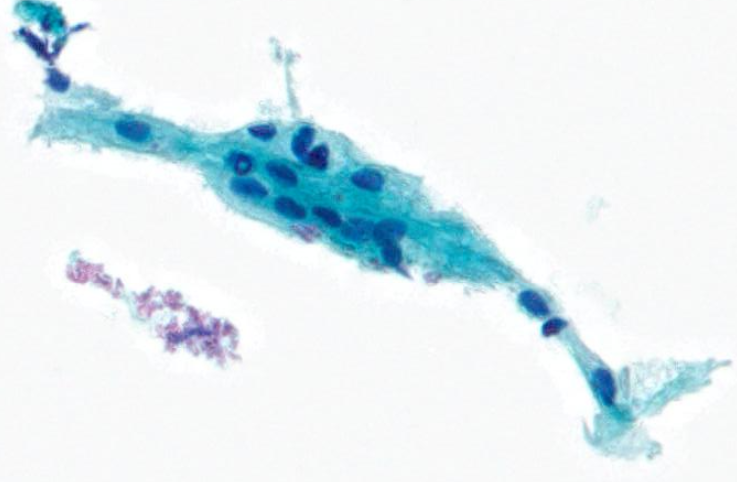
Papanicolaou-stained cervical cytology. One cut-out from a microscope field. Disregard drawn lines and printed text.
Squamous metaplasia.